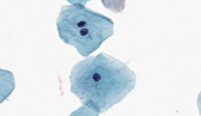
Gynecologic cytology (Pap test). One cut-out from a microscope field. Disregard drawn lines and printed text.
Seen here: intermediate squamous cell(s) (category: normal cellular component).